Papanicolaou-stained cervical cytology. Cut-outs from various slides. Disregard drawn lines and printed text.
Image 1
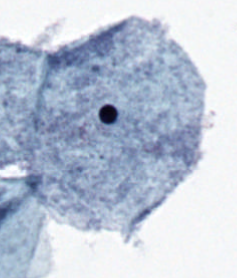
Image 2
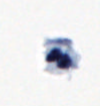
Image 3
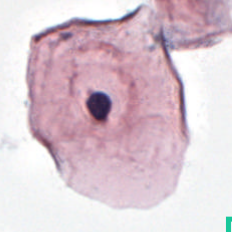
Image 1: Gardnerella vaginalis
Image 2: neutrophil(s)
Image 3: superficial squamous cell(s)